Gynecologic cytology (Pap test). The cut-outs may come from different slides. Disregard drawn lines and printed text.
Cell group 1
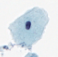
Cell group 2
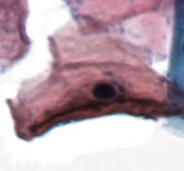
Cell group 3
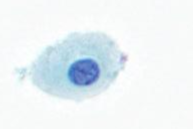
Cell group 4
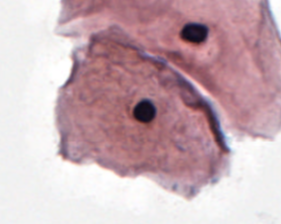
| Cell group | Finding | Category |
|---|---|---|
| 1 | intermediate squamous cell(s) | normal cellular component |
| 2 | superficial squamous cell(s) | normal cellular component |
| 3 | parabasal cell(s) | normal cellular component |
| 4 | superficial squamous cell(s) | normal cellular component |